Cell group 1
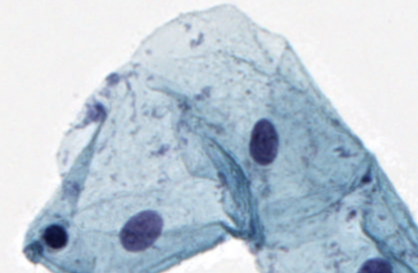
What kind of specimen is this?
Cervical cytology, Papanicolaou stain.
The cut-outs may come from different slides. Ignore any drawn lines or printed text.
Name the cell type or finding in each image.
This shows intermediate squamous cell(s).
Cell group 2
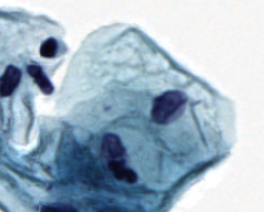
Intermediate squamous cell(s).